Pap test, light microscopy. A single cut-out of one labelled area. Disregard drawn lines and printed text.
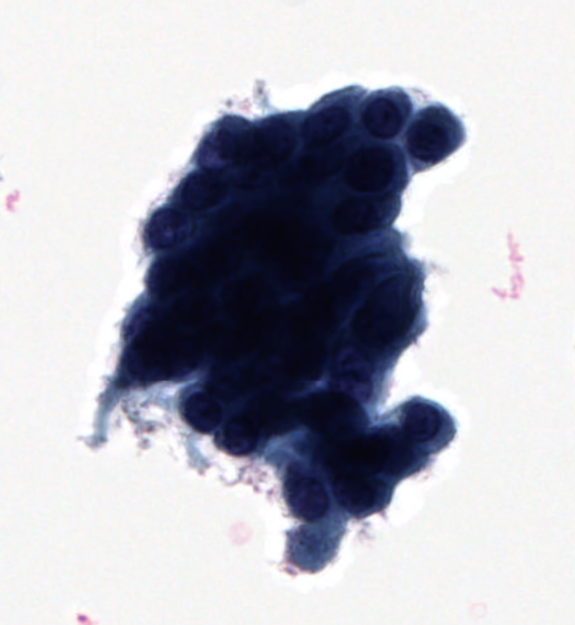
Endocervical glandular cell(s).